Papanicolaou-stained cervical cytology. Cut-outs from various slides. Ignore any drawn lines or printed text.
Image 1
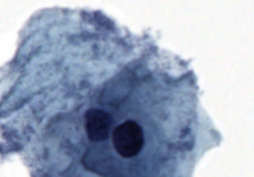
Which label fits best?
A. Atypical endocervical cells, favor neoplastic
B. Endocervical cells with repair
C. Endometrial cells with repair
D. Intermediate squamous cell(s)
D. Intermediate squamous cell(s)
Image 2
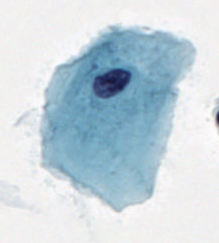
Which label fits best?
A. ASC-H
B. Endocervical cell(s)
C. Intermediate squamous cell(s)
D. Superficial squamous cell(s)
C. Intermediate squamous cell(s)
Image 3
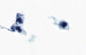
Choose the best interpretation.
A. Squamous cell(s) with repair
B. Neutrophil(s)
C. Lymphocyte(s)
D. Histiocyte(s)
B. Neutrophil(s)